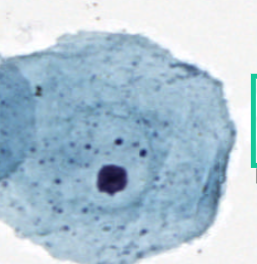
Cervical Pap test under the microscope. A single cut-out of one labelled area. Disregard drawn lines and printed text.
Intermediate squamous cell(s). Category: normal cellular component.